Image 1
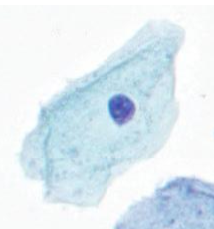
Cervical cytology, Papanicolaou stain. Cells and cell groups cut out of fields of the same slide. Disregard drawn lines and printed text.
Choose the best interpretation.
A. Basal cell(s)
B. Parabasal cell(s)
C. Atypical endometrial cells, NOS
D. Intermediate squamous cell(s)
D. Intermediate squamous cell(s)
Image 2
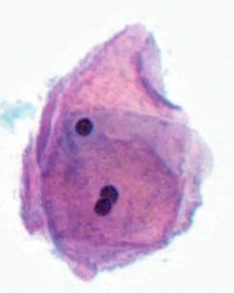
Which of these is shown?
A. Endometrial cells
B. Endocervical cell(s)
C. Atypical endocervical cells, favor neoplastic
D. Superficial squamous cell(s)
D. Superficial squamous cell(s)